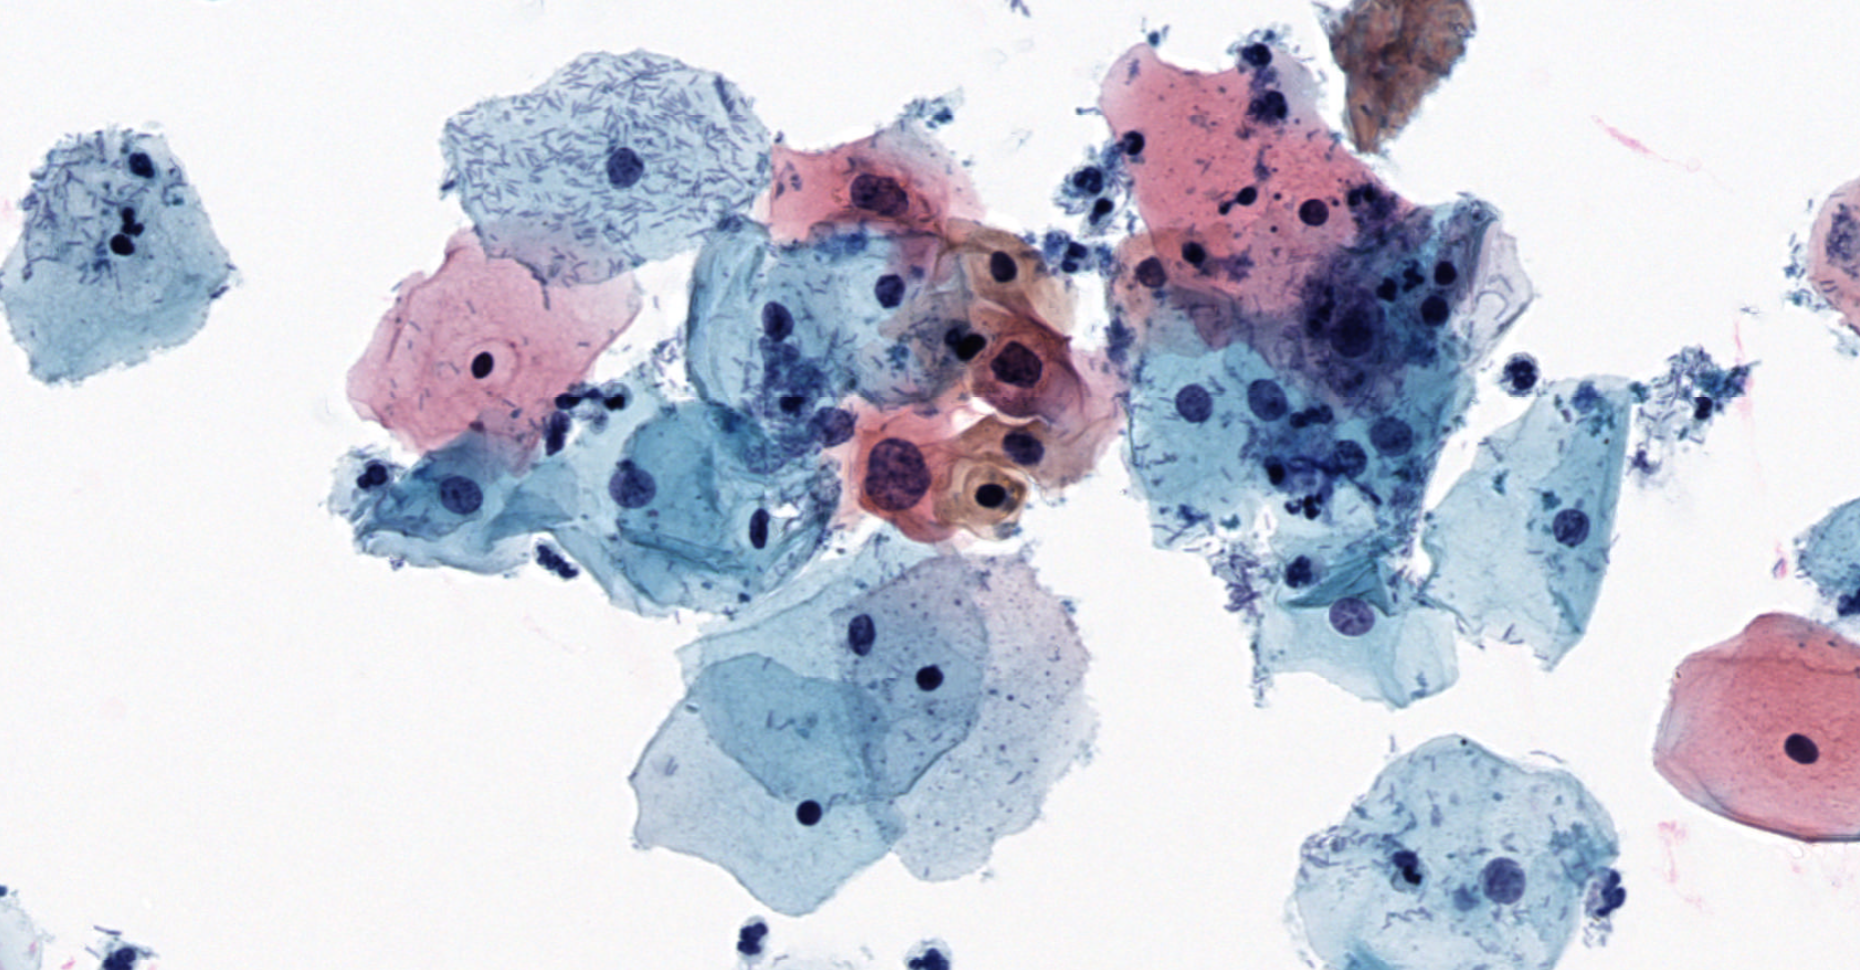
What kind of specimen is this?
Papanicolaou-stained cervical cytology.
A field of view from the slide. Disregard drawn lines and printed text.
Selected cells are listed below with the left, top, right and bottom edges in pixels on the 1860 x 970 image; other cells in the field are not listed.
Superficial squamous cell(s) at left=0, top=128, right=254, bottom=418
Superficial squamous cell(s) at left=590, top=648, right=1053, bottom=949
Intermediate squamous cell(s) at left=1136, top=294, right=1661, bottom=705
Superficial squamous cell(s) at left=1143, top=45, right=1560, bottom=285
Intermediate squamous cell(s) at left=1276, top=731, right=1628, bottom=969